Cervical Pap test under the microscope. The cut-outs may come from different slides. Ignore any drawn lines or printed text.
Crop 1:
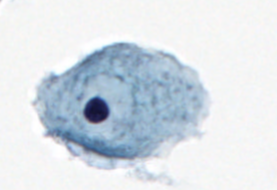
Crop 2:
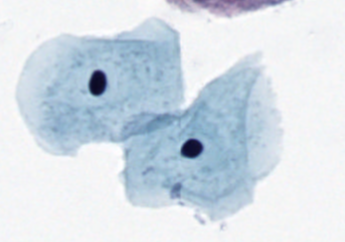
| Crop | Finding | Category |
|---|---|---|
| 1 | intermediate squamous cell(s) | normal cellular component |
| 2 | superficial squamous cell(s) | normal cellular component |